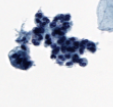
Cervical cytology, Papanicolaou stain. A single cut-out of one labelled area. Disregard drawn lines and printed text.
This shows neutrophil(s).